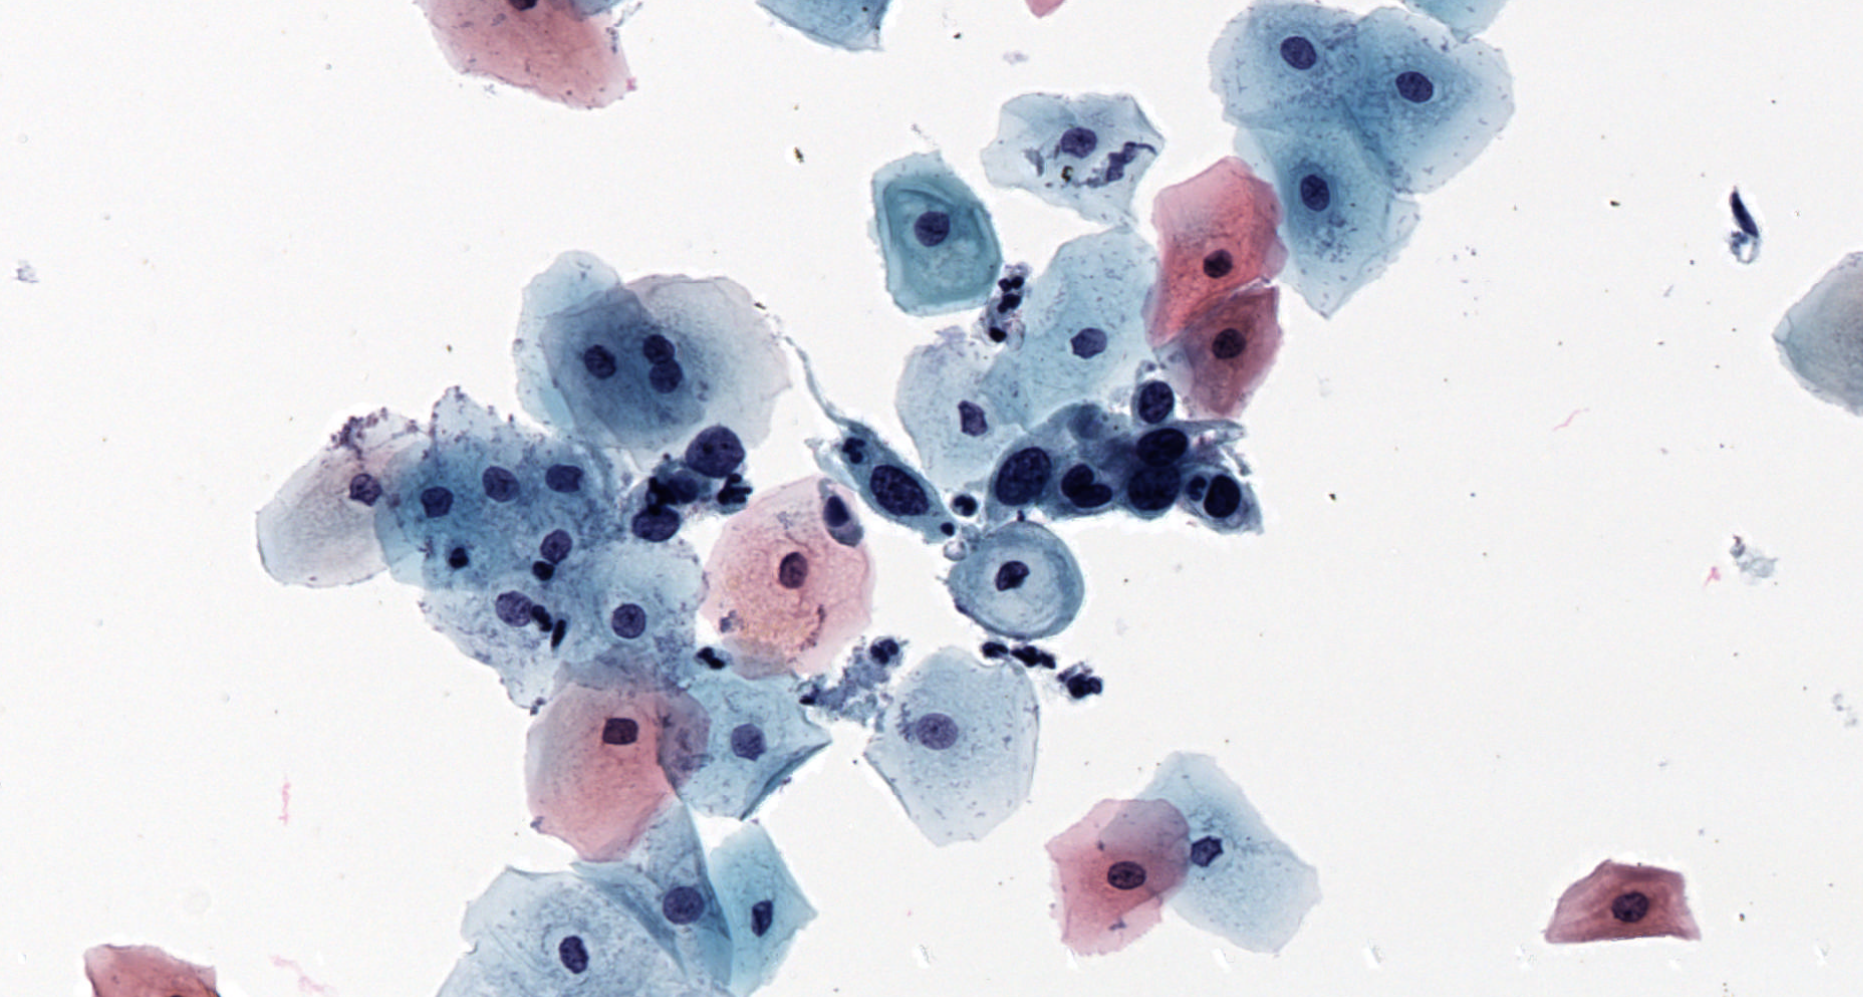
Papanicolaou-stained cervical cytology.
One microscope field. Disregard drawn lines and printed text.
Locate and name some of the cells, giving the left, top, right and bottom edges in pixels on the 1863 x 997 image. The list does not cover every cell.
High-grade squamous intraepithelial lesion (HSIL) at left=578, top=393, right=768, bottom=547
High-grade squamous intraepithelial lesion (HSIL) at left=608, top=408, right=756, bottom=574
High-grade squamous intraepithelial lesion (HSIL) at left=779, top=388, right=973, bottom=559
High-grade squamous intraepithelial lesion (HSIL) at left=783, top=334, right=962, bottom=552
High-grade squamous intraepithelial lesion (HSIL) at left=974, top=358, right=1300, bottom=565